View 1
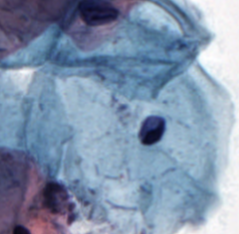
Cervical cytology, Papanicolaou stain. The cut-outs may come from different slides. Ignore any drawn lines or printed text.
The finding here is intermediate squamous cell(s).
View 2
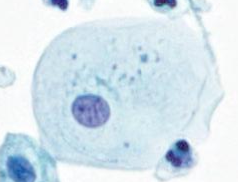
Interpretation: intermediate squamous cell(s).
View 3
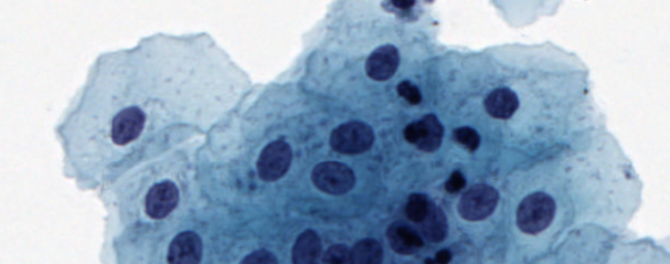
Seen here: intermediate squamous cell(s) (category: normal cellular component).
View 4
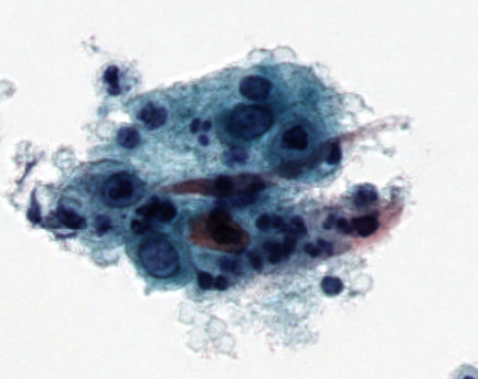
Seen here: HSIL (category: epithelial cell abnormality, squamous).
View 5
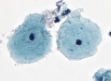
The finding here is superficial squamous cell(s).
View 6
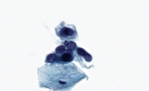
This shows HSIL.
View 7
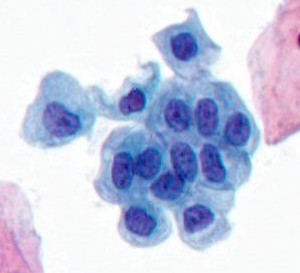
Interpretation: atypical squamous cells of undetermined significance (ASC-US).
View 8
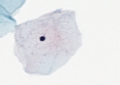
Read as superficial squamous cell(s).